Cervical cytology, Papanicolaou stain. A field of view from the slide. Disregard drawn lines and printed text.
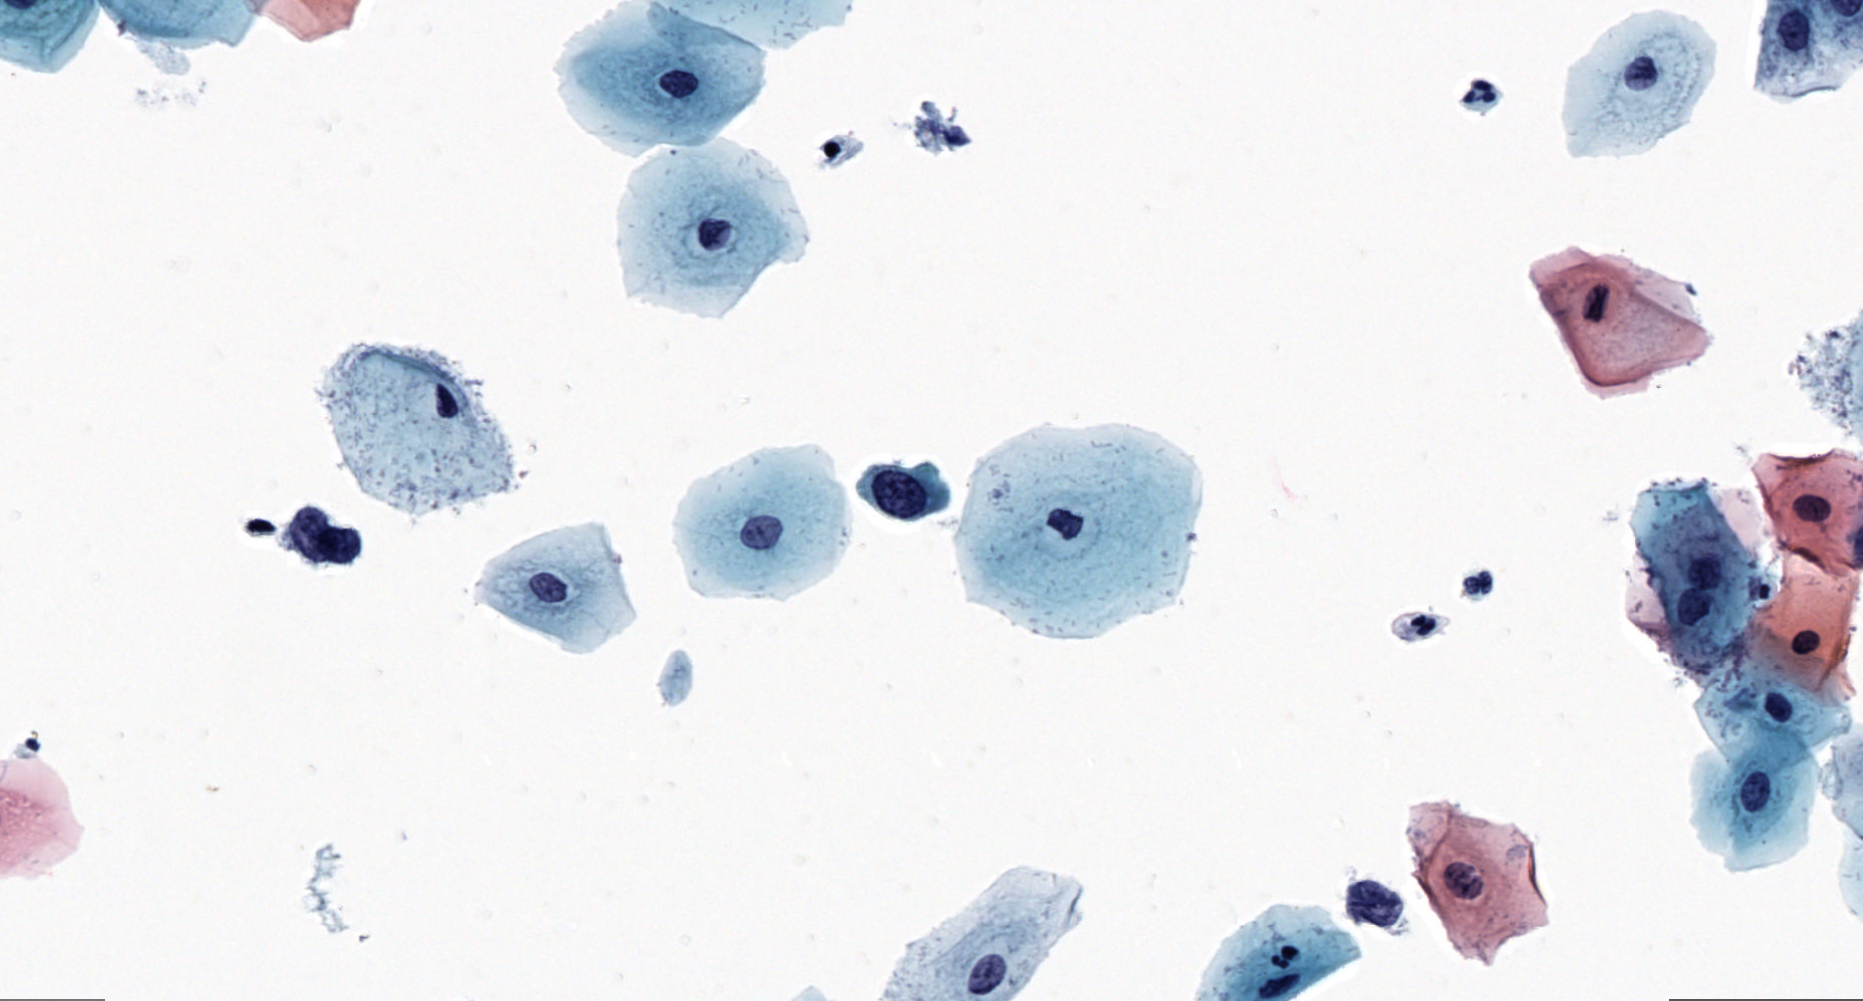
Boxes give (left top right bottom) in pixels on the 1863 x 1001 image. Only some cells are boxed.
- (291 300 572 523): superficial squamous cell(s)
- (828 423 976 549): high-grade squamous intraepithelial lesion (HSIL)
- (1480 216 1737 403): superficial squamous cell(s)